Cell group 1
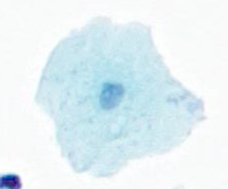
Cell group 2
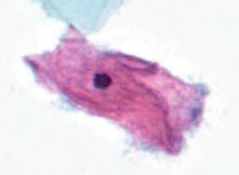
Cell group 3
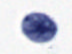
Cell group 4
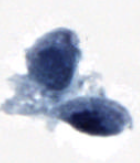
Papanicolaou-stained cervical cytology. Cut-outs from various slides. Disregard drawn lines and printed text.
Cell group 1: intermediate squamous cell(s)
Cell group 2: superficial squamous cell(s)
Cell group 3: lymphocyte(s)
Cell group 4: parabasal cell(s)